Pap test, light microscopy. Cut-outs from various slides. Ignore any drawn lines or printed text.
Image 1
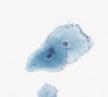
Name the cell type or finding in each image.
This shows squamous cell(s) with a perinuclear halo.
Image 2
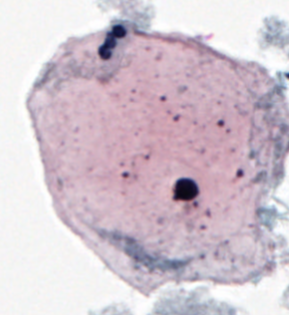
This shows superficial squamous cell(s).
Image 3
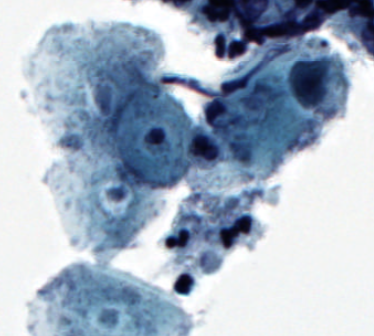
Seen here: shift in flora suggestive of bacterial vaginosis (category: organism).
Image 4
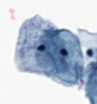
Seen here: shift in flora suggestive of bacterial vaginosis (category: organism).